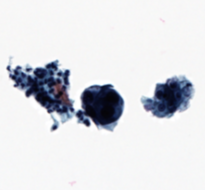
Cervical cytology, Papanicolaou stain.
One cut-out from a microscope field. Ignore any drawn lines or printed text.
This shows low-grade squamous intraepithelial lesion (LSIL).